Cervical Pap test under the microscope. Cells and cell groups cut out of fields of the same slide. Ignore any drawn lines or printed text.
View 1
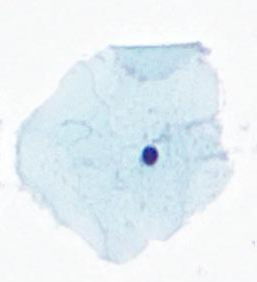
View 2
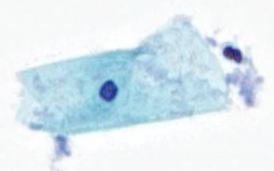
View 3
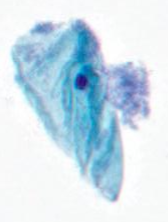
View 1: superficial squamous cell(s)
View 2: intermediate squamous cell(s)
View 3: intermediate squamous cell(s)